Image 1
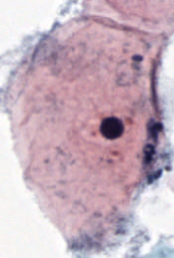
Papanicolaou-stained cervical cytology.
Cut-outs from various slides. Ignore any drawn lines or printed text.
Read as superficial squamous cell(s).
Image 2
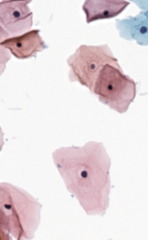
This shows superficial squamous cell(s).
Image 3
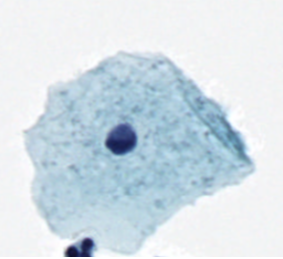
Read as intermediate squamous cell(s).
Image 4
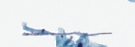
Fungal organisms morphologically consistent with Candida spp. Category: organism.
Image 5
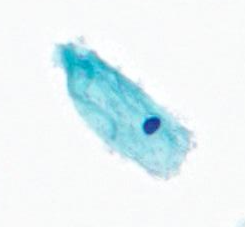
Seen here: superficial squamous cell(s) (category: normal cellular component).